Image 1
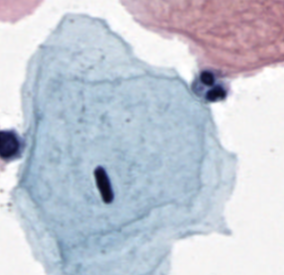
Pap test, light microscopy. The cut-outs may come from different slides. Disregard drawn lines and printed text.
Seen here: superficial squamous cell(s) (category: normal cellular component).
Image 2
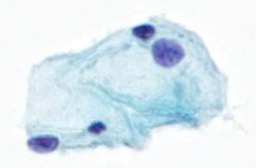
Intermediate squamous cell(s). Category: normal cellular component.
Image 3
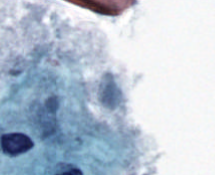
The finding here is Trichomonas vaginalis.
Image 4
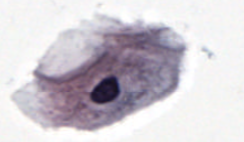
Seen here: superficial squamous cell(s) (category: normal cellular component).
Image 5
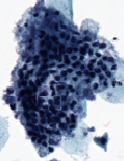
Endocervical glandular cell(s). Category: normal cellular component.
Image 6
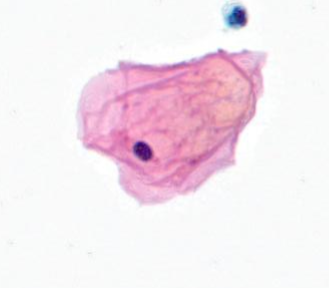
Read as superficial squamous cell(s).